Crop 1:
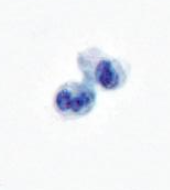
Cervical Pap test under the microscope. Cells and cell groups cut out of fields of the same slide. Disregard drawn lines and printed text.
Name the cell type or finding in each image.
This shows neutrophil(s).
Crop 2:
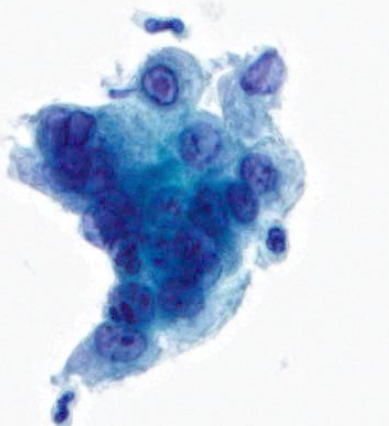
This shows endocervical glandular cell(s).
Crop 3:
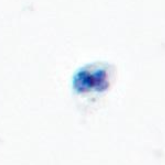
This shows neutrophil(s).
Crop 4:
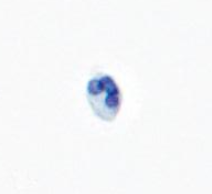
The finding here is neutrophil(s).
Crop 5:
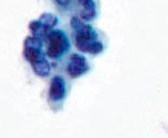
Interpretation: neutrophil(s).
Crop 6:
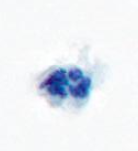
Interpretation: neutrophil(s).
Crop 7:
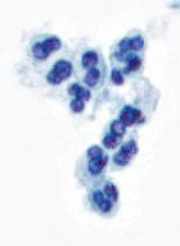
The finding here is neutrophil(s).
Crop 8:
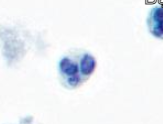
Interpretation: neutrophil(s).